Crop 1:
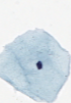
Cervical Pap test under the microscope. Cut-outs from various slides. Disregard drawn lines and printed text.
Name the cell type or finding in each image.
Seen here: superficial squamous cell(s) (category: normal cellular component).
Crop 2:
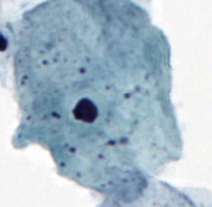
Superficial squamous cell(s). Category: normal cellular component.
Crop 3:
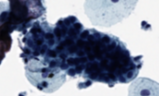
Basal cell(s).
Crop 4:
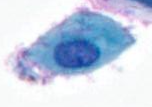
Seen here: parabasal cell(s) (category: normal cellular component).